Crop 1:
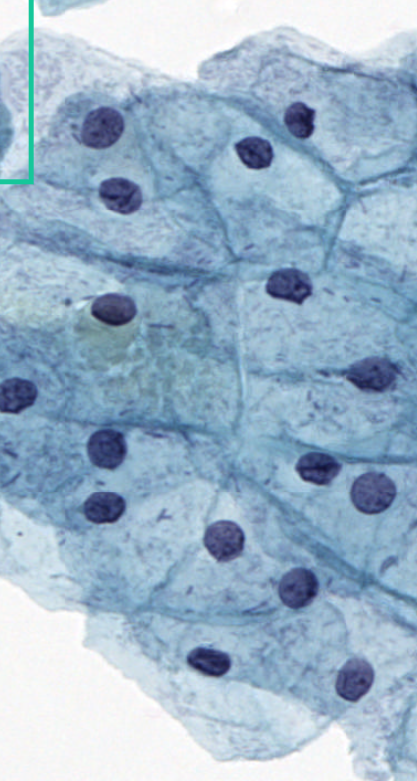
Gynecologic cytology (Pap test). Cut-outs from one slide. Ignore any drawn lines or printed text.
{"finding": "intermediate squamous cell(s)", "category": "normal cellular component"}
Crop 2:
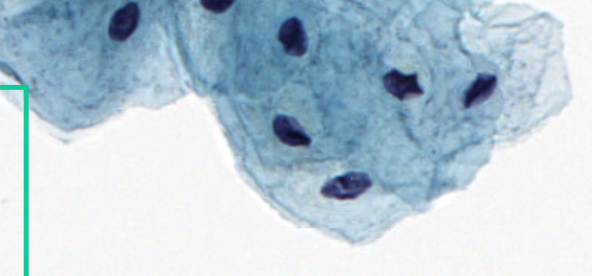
{"finding": "intermediate squamous cell(s)", "category": "normal cellular component"}
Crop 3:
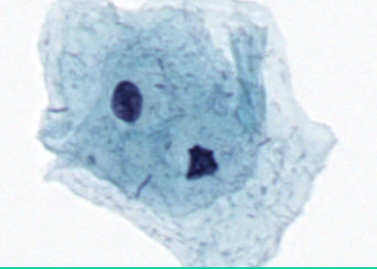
{"finding": "intermediate squamous cell(s)", "category": "normal cellular component"}